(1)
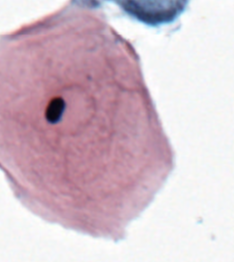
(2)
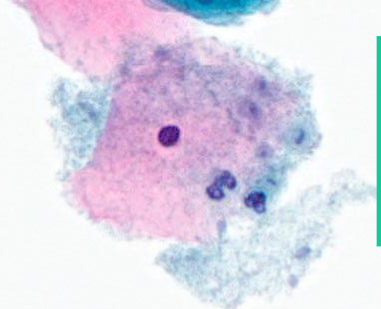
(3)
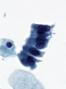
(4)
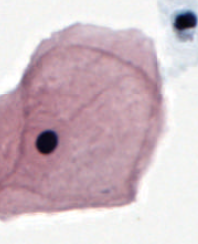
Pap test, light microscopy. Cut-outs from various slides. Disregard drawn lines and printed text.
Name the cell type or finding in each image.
Image 1: superficial squamous cell(s)
Image 2: Trichomonas vaginalis
Image 3: endocervical glandular cell(s)
Image 4: superficial squamous cell(s)